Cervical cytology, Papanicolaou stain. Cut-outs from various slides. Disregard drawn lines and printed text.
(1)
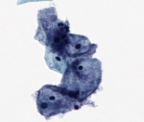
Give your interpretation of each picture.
Gardnerella vaginalis.
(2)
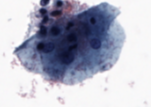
This shows Gardnerella vaginalis.